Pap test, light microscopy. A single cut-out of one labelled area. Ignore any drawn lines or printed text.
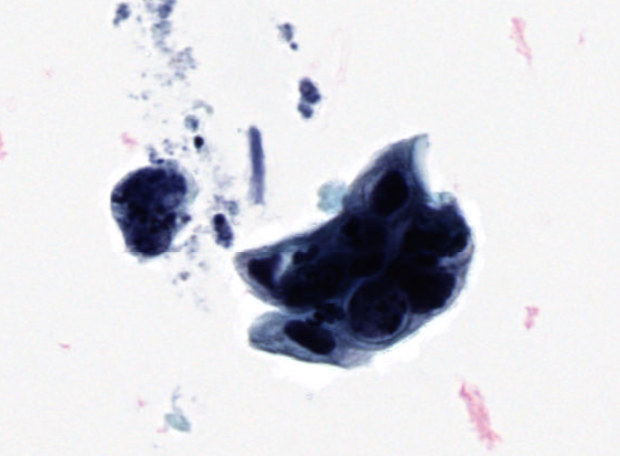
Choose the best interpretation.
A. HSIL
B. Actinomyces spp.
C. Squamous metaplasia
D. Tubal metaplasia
A. HSIL